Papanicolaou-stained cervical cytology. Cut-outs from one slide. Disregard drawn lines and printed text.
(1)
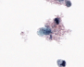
The finding here is Trichomonas vaginalis.
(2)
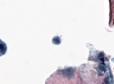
This shows Trichomonas vaginalis.
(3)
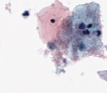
Read as Trichomonas vaginalis.
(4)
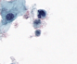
Trichomonas vaginalis.
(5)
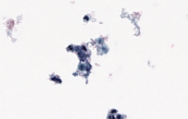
This shows Trichomonas vaginalis.
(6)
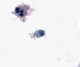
Seen here: Trichomonas vaginalis (category: organism).
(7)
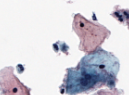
Trichomonas vaginalis. Category: organism.
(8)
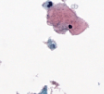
Read as Trichomonas vaginalis.